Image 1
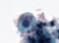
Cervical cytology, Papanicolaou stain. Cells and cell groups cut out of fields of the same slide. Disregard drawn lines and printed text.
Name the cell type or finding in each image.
Interpretation: parabasal cell(s).
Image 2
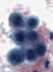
The finding here is basal cell(s).
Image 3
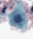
Parabasal cell(s). Category: normal cellular component.
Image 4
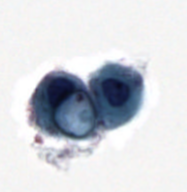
Interpretation: parabasal cell(s).
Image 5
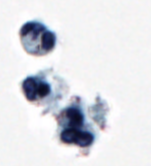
Read as polymorphonuclear neutrophil(s).